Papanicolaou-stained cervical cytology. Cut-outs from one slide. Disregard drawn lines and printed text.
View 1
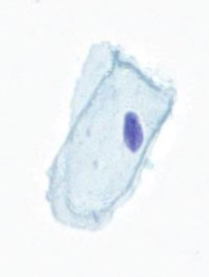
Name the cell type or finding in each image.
Seen here: intermediate squamous cell(s) (category: normal cellular component).
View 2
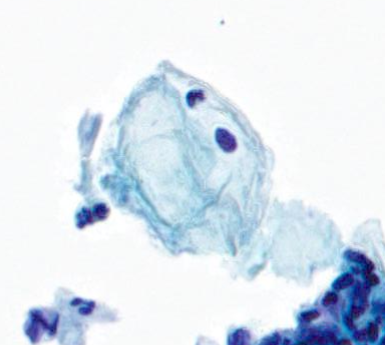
Seen here: superficial squamous cell(s) (category: normal cellular component).
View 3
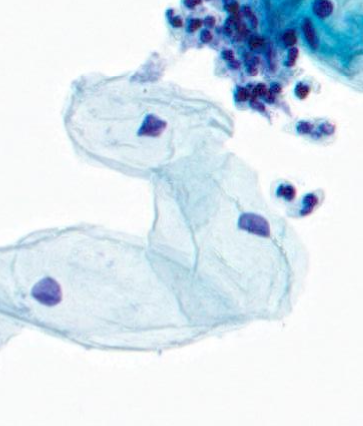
Intermediate squamous cell(s). Category: normal cellular component.
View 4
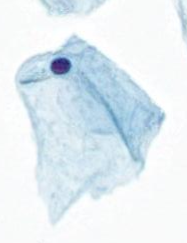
Interpretation: superficial squamous cell(s).